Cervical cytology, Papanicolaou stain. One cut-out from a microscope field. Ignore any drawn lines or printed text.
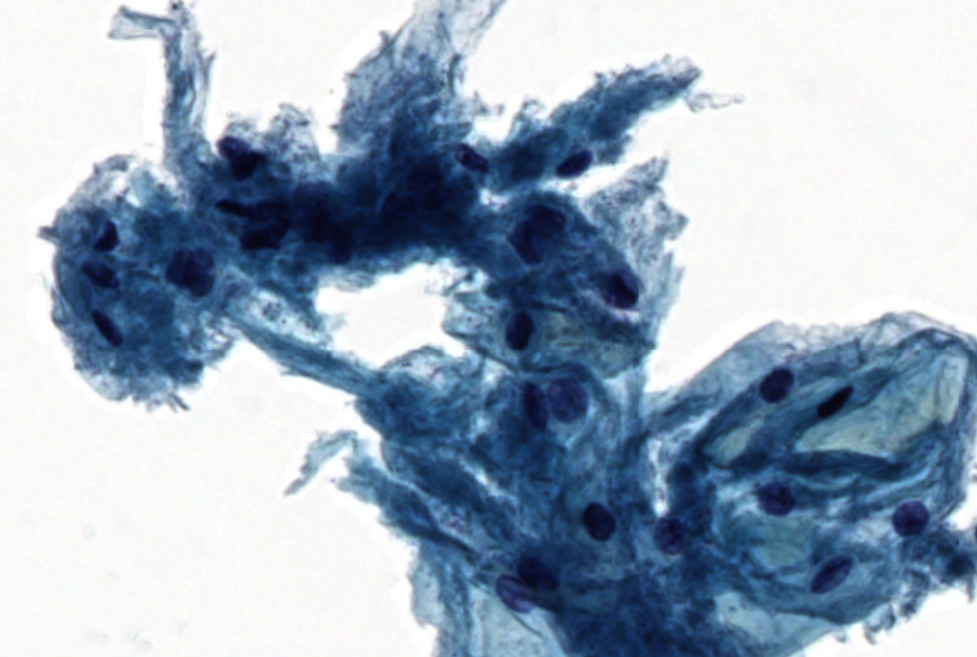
Seen here: Gardnerella vaginalis (category: organism).